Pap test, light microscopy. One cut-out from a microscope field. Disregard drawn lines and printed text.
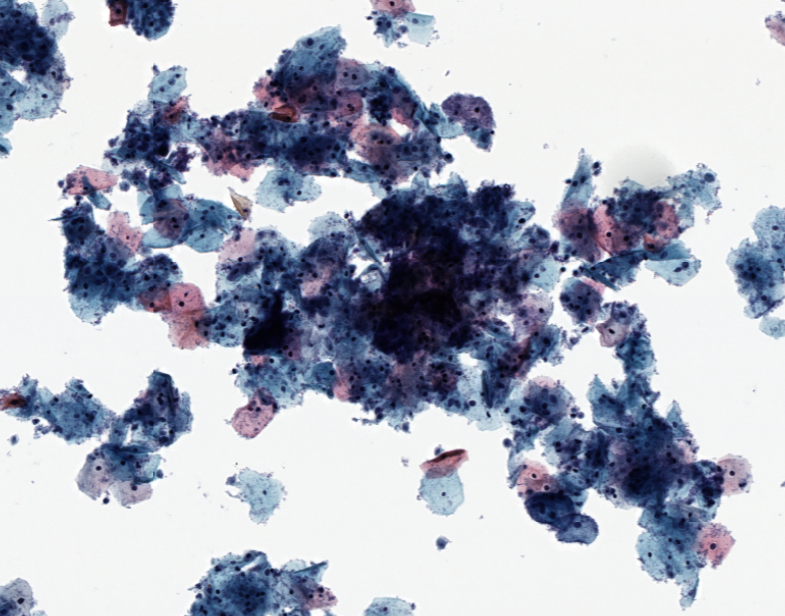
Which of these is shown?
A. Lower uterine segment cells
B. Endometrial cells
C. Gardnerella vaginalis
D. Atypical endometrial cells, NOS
C. Gardnerella vaginalis